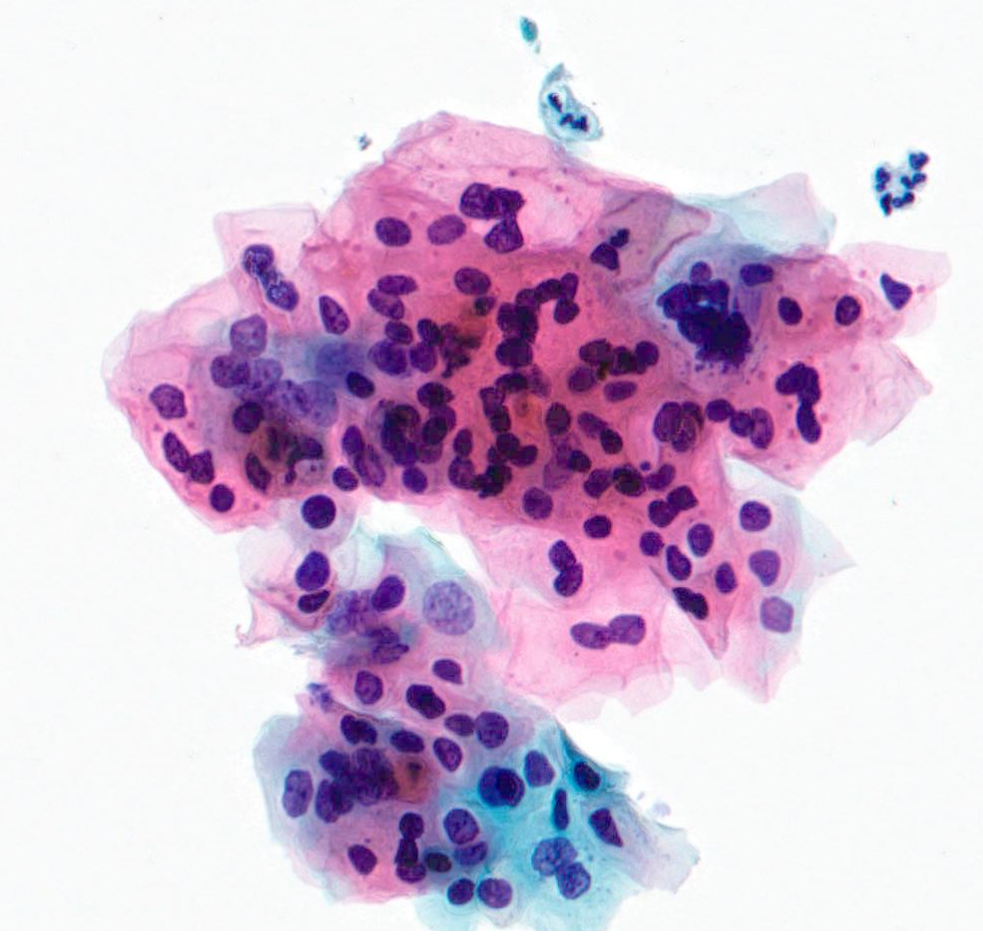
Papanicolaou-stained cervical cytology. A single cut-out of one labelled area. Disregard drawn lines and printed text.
{"finding": "ASC-US", "category": "epithelial cell abnormality, squamous"}